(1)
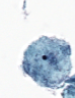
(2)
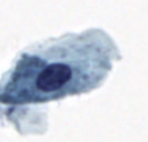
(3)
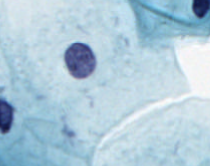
Cervical Pap test under the microscope.
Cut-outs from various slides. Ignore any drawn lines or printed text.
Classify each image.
Image 1: shift in flora suggestive of bacterial vaginosis
Image 2: intermediate squamous cell(s)
Image 3: intermediate squamous cell(s)